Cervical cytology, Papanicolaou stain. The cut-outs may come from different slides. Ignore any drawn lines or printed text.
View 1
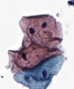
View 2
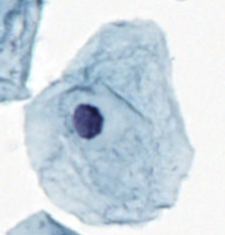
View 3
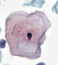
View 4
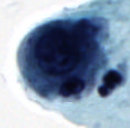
View 1: superficial squamous cell(s)
View 2: intermediate squamous cell(s)
View 3: superficial squamous cell(s)
View 4: parabasal cell(s)